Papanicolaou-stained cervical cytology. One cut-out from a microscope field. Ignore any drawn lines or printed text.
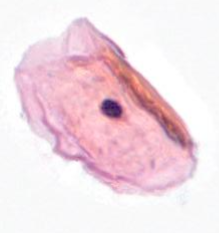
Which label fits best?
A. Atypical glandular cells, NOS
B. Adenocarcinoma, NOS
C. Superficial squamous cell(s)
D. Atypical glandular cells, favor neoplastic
C. Superficial squamous cell(s)